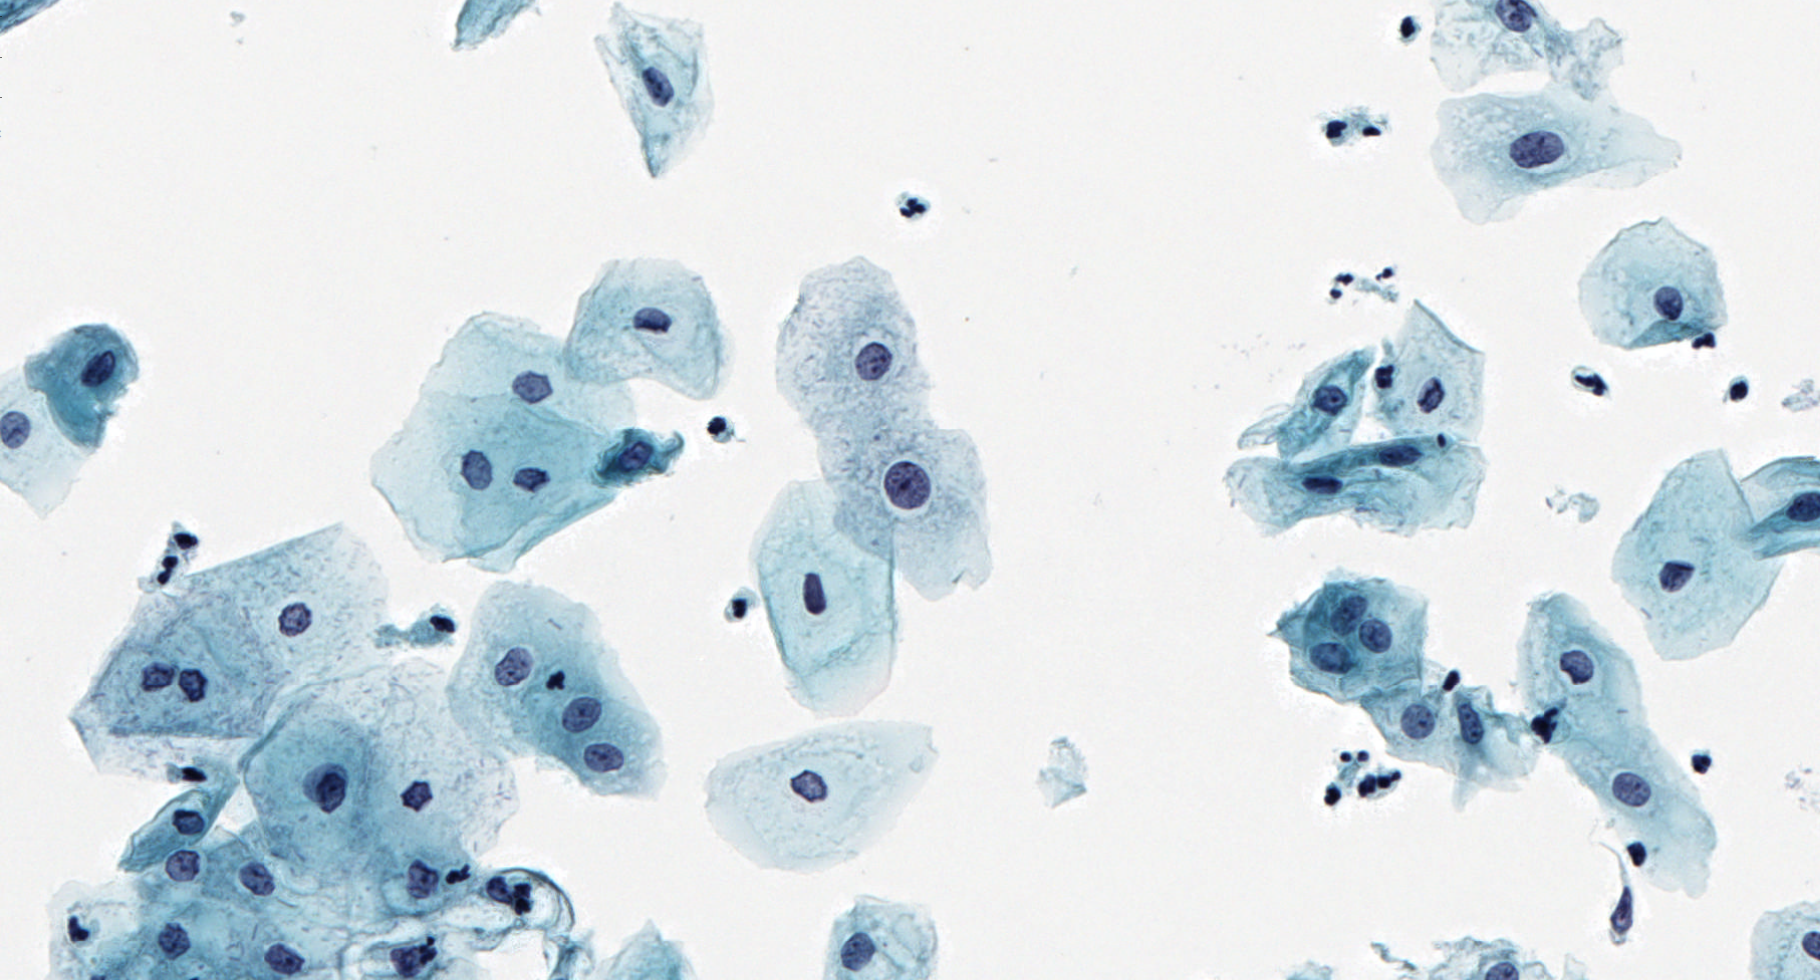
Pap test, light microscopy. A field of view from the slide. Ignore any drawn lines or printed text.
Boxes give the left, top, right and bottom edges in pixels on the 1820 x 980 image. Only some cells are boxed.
Intermediate squamous cell(s) at left=0, top=290, right=172, bottom=475
Intermediate squamous cell(s) at left=186, top=521, right=404, bottom=702
Intermediate squamous cell(s) at left=351, top=380, right=614, bottom=579
Intermediate squamous cell(s) at left=433, top=566, right=673, bottom=826
Intermediate squamous cell(s) at left=552, top=254, right=734, bottom=417
Intermediate squamous cell(s) at left=574, top=0, right=737, bottom=201
Intermediate squamous cell(s) at left=679, top=706, right=950, bottom=886
Intermediate squamous cell(s) at left=740, top=458, right=919, bottom=733
Intermediate squamous cell(s) at left=742, top=233, right=971, bottom=479
Intermediate squamous cell(s) at left=1511, top=578, right=1663, bottom=781
Intermediate squamous cell(s) at left=1562, top=213, right=1749, bottom=379
Intermediate squamous cell(s) at left=1611, top=453, right=1797, bottom=686